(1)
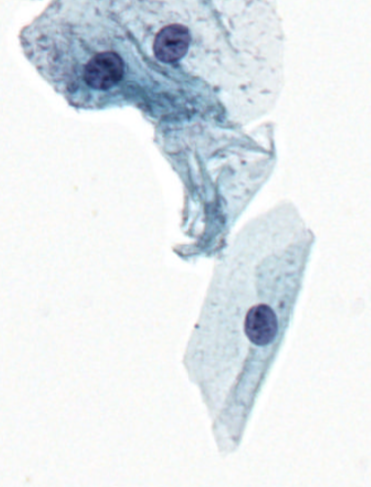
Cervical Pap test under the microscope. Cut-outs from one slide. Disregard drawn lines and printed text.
This shows intermediate squamous cell(s).
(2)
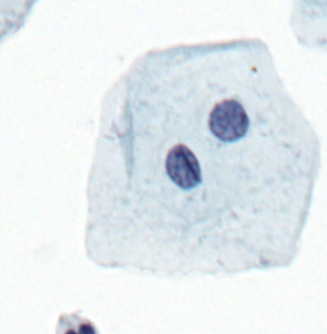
Interpretation: intermediate squamous cell(s).
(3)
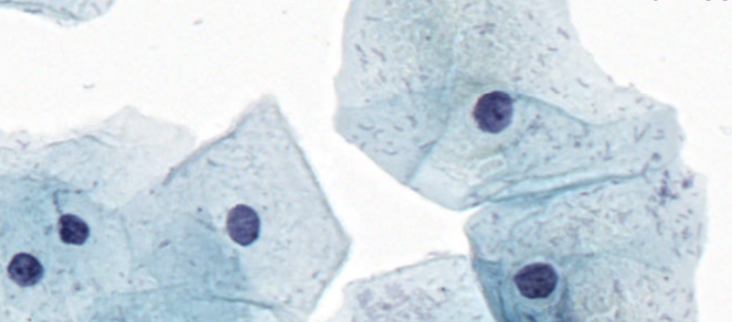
Seen here: intermediate squamous cell(s) (category: normal cellular component).
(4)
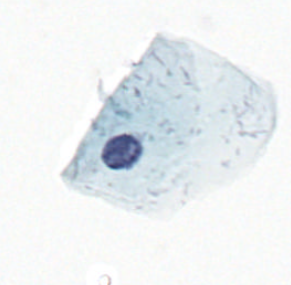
Seen here: intermediate squamous cell(s) (category: normal cellular component).